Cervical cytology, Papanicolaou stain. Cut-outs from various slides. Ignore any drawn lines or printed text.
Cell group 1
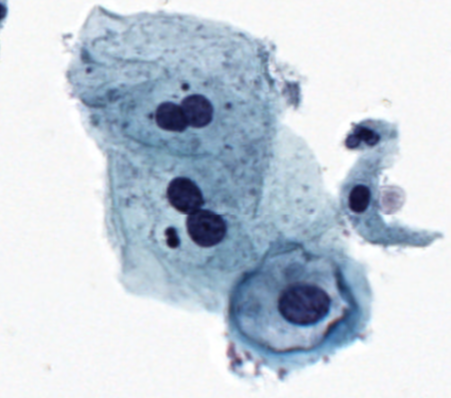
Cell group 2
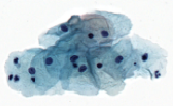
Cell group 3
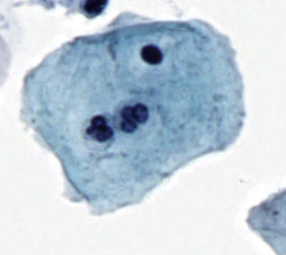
Cell group 1: ASC-US
Cell group 2: intermediate squamous cell(s)
Cell group 3: superficial squamous cell(s)